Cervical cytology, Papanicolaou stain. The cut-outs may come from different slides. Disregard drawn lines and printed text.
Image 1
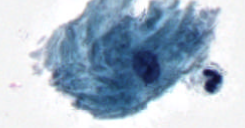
{"finding": "intermediate squamous cell(s)", "category": "normal cellular component"}
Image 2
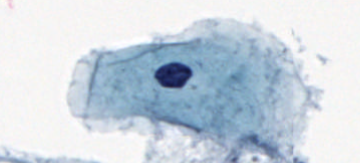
{"finding": "intermediate squamous cell(s)", "category": "normal cellular component"}
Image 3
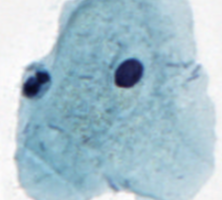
{"finding": "superficial squamous cell(s)", "category": "normal cellular component"}
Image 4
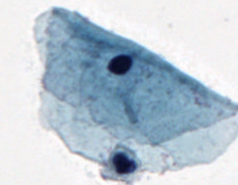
{"finding": "intermediate squamous cell(s)", "category": "normal cellular component"}
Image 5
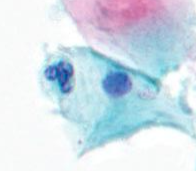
{"finding": "intermediate squamous cell(s)", "category": "normal cellular component"}